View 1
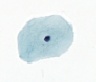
Cervical cytology, Papanicolaou stain.
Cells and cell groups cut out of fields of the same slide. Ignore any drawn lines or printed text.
Finding: superficial squamous cell(s)
Category: normal cellular component
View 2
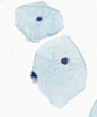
Finding: superficial squamous cell(s)
Category: normal cellular component
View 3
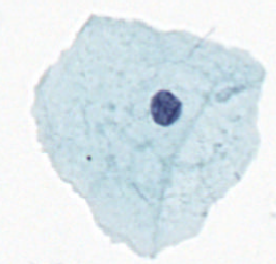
Finding: intermediate squamous cell(s)
Category: normal cellular component